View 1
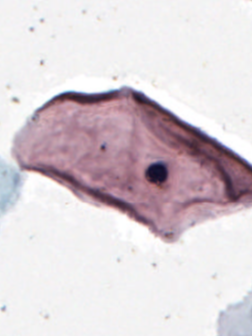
Cervical Pap test under the microscope.
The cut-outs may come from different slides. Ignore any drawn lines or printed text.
Superficial squamous cell(s).
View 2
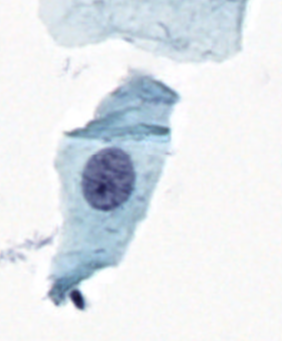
Seen here: intermediate squamous cell(s) (category: normal cellular component).
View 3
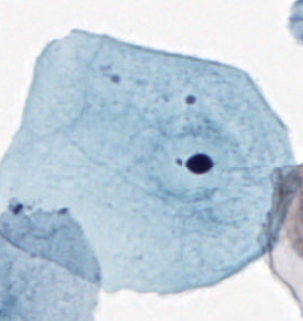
The finding here is superficial squamous cell(s).
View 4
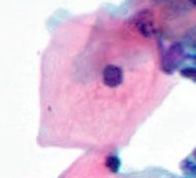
This shows superficial squamous cell(s).
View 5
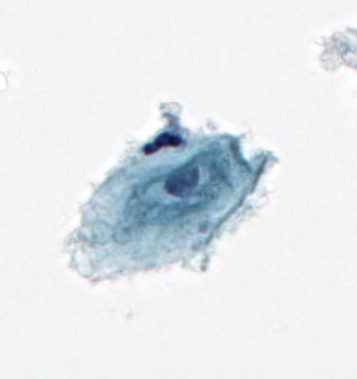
Intermediate squamous cell(s). Category: normal cellular component.